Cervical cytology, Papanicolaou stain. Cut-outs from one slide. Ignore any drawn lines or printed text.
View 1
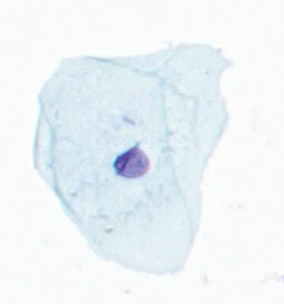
Read as intermediate squamous cell(s).
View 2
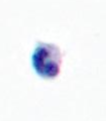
Read as polymorphonuclear neutrophil(s).
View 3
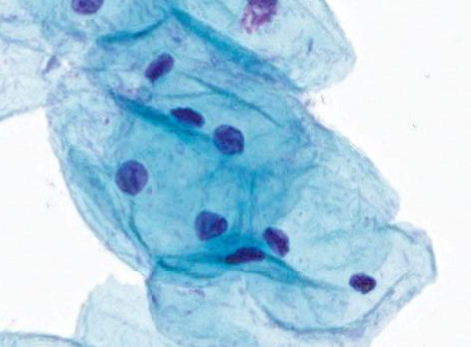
Interpretation: intermediate squamous cell(s).
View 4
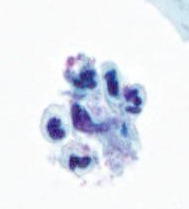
This shows polymorphonuclear neutrophil(s).
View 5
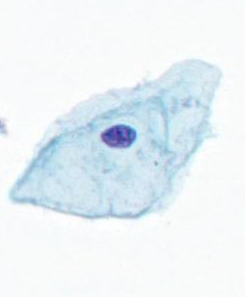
The finding here is intermediate squamous cell(s).
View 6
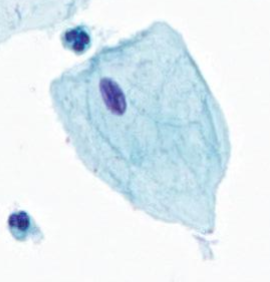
The finding here is intermediate squamous cell(s).